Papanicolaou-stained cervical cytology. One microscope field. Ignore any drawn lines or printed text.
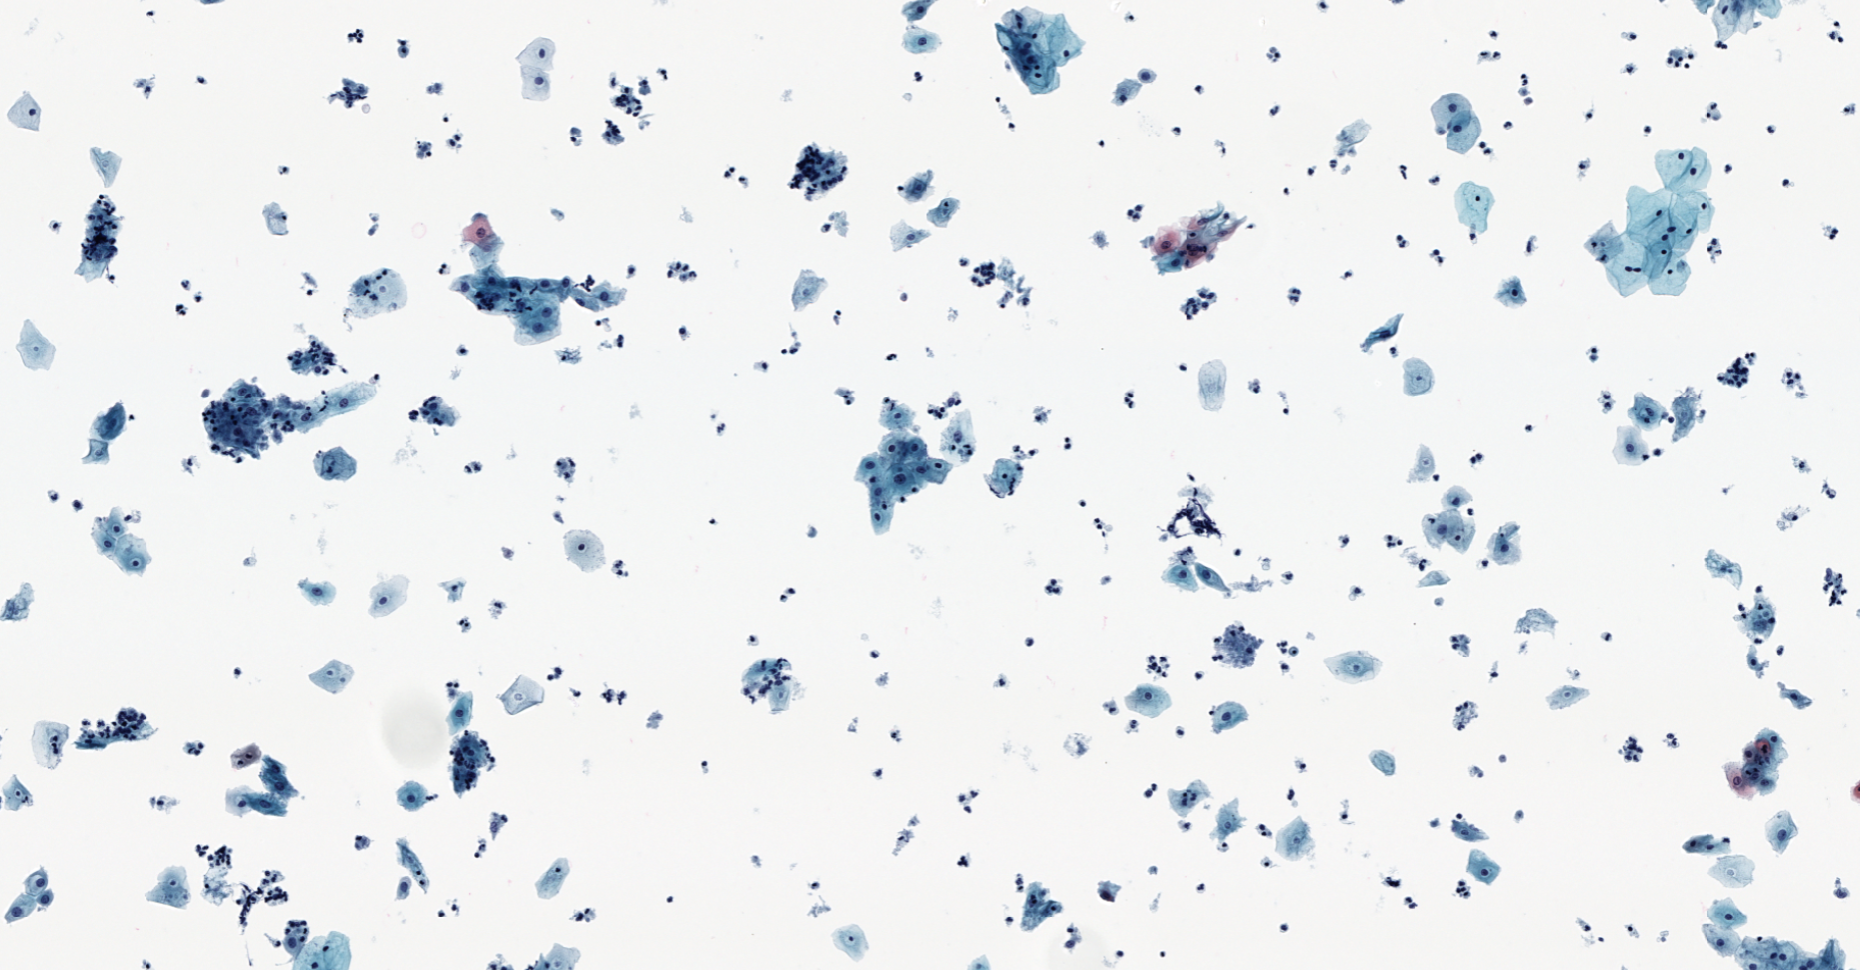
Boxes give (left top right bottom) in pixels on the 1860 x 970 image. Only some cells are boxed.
1. Squamous metaplasia: (207 729 314 829)
2. Intermediate squamous cell(s): (833 410 985 536)
3. Squamous metaplasia: (1096 45 1183 98)
4. Squamous metaplasia: (1158 553 1250 615)